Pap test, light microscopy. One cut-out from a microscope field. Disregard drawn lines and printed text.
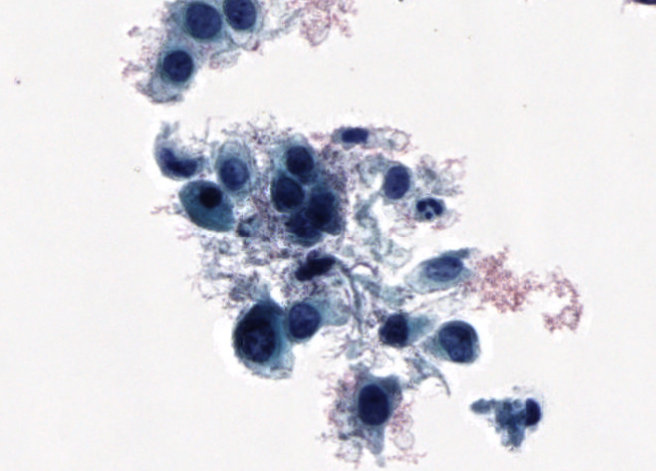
Squamous cell carcinoma (SCC). Category: epithelial cell abnormality, squamous.